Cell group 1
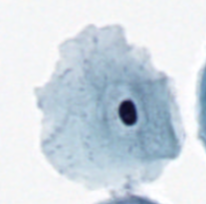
Cervical Pap test under the microscope.
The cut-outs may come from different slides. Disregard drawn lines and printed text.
Finding: superficial squamous cell(s)
Category: normal cellular component
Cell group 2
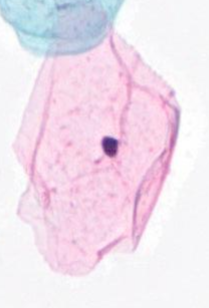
Finding: superficial squamous cell(s)
Category: normal cellular component
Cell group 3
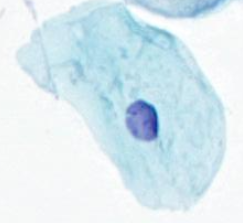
Finding: intermediate squamous cell(s)
Category: normal cellular component
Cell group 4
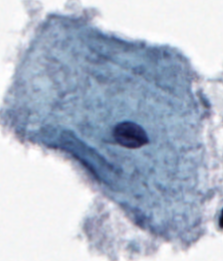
Finding: intermediate squamous cell(s)
Category: normal cellular component